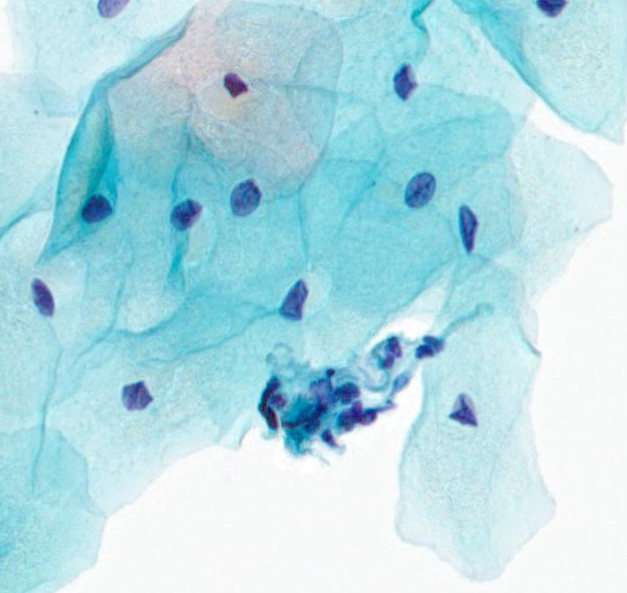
Gynecologic cytology (Pap test).
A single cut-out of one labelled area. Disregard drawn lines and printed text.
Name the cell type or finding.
Seen here: intermediate squamous cell(s) (category: normal cellular component).